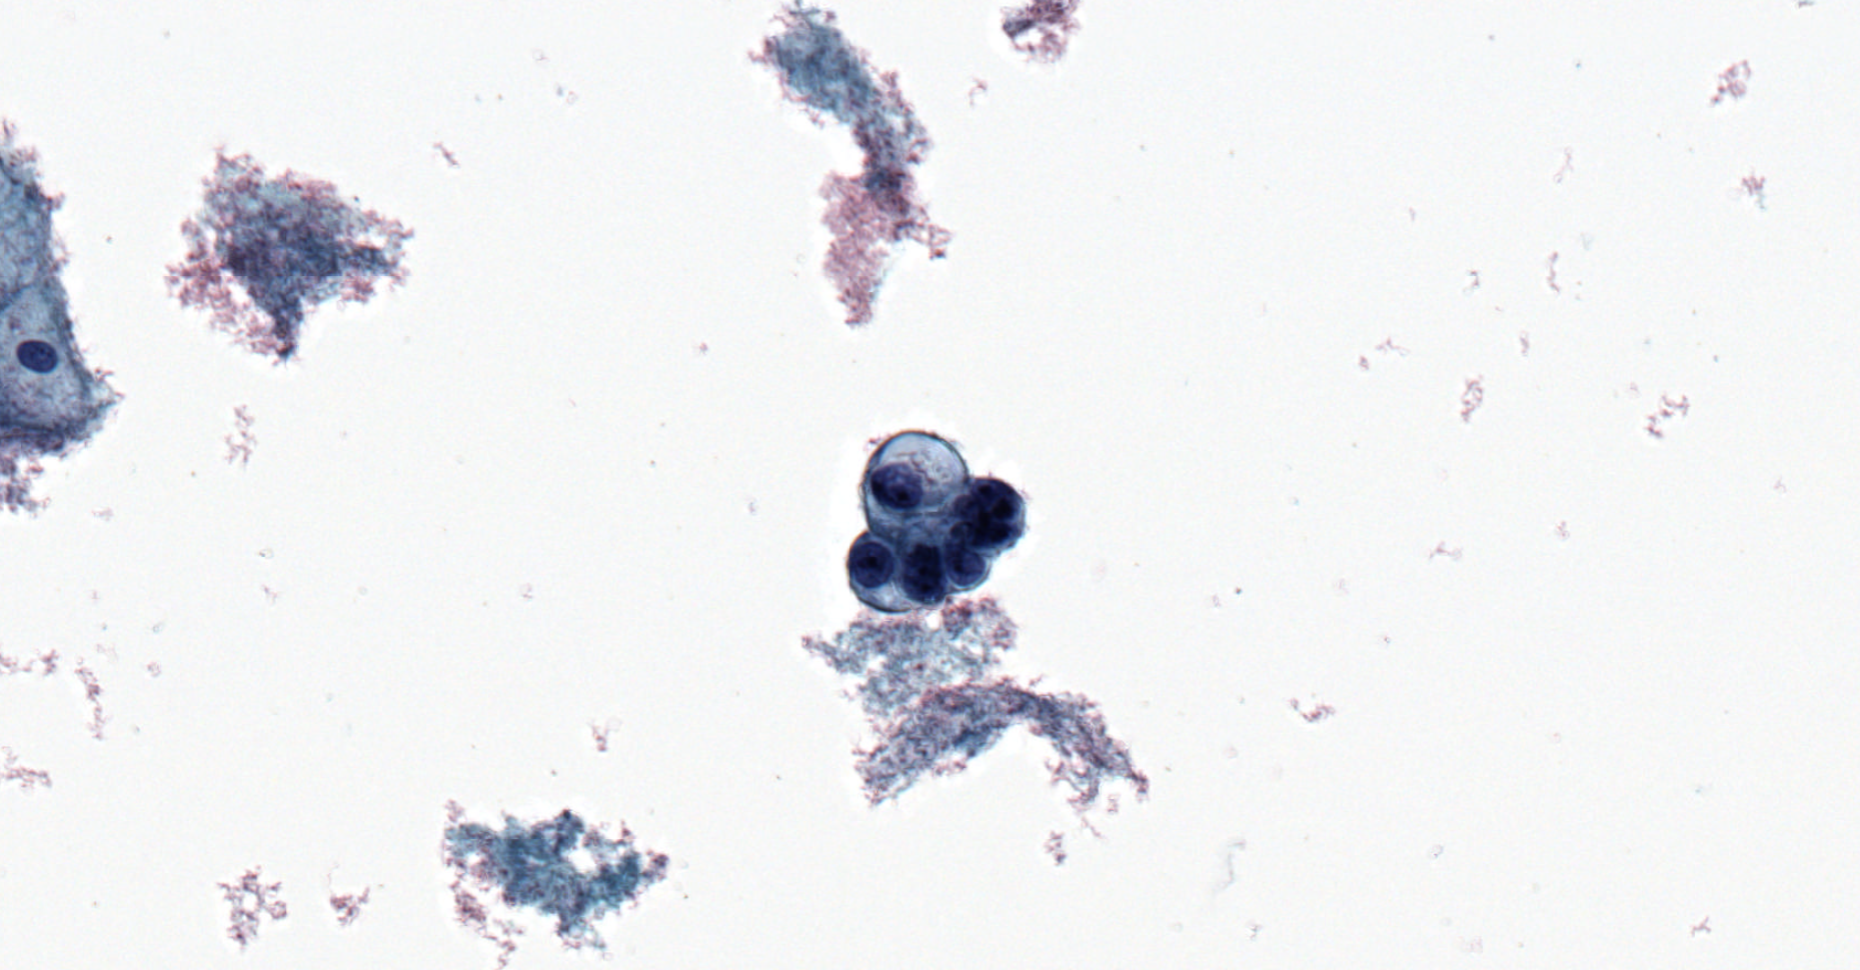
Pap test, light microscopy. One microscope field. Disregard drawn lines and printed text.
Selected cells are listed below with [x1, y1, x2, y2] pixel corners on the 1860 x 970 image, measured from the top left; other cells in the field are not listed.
1. Intermediate squamous cell(s): [6, 180, 153, 530]